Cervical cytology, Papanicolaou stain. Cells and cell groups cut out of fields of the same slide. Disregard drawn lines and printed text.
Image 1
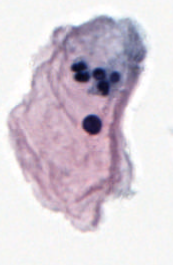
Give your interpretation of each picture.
This shows superficial squamous cell(s).
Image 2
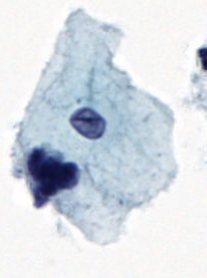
Read as intermediate squamous cell(s).
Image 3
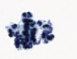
The finding here is polymorphonuclear neutrophil(s).